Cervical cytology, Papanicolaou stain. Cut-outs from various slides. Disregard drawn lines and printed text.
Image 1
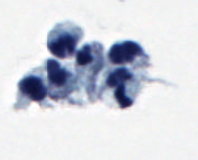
Finding: polymorphonuclear neutrophil(s)
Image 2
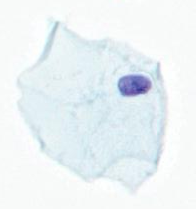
Finding: intermediate squamous cell(s)
Category: normal cellular component
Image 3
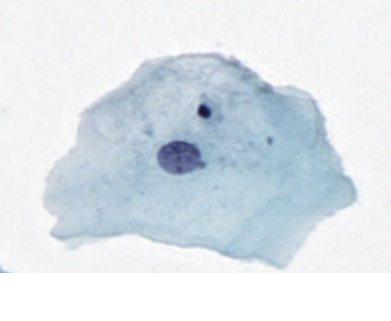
Finding: intermediate squamous cell(s)
Category: normal cellular component
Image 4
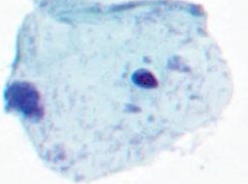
Finding: superficial squamous cell(s)
Category: normal cellular component
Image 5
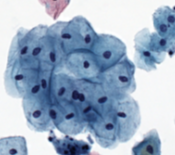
Finding: intermediate squamous cell(s)
Category: normal cellular component
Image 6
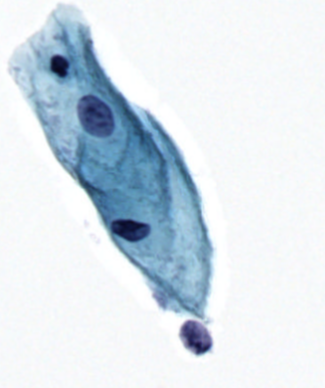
Finding: intermediate squamous cell(s)
Category: normal cellular component
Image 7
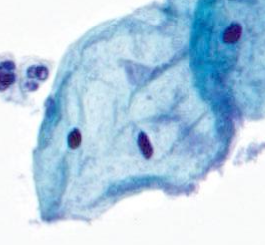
Finding: shift in flora suggestive of bacterial vaginosis
Category: organism
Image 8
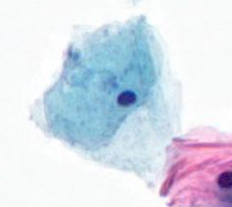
Finding: superficial squamous cell(s)
Category: normal cellular component